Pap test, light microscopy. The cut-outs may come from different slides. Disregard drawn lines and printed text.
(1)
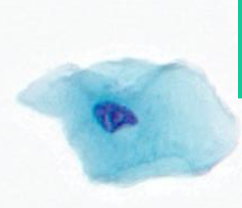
Seen here: intermediate squamous cell(s) (category: normal cellular component).
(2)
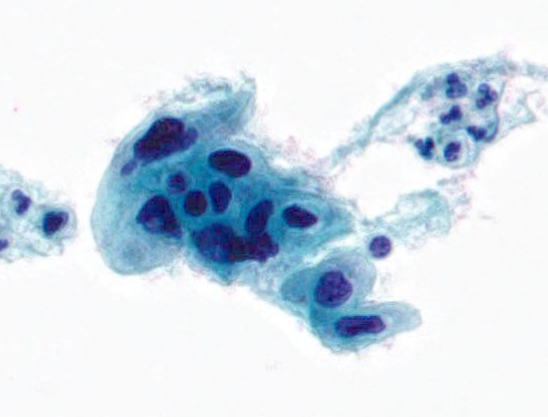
This shows high-grade squamous intraepithelial lesion (HSIL).
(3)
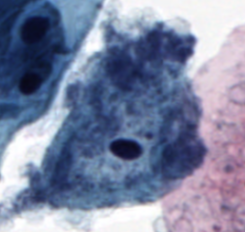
Gardnerella vaginalis (shift in flora suggestive of bacterial vaginosis). Category: organism.
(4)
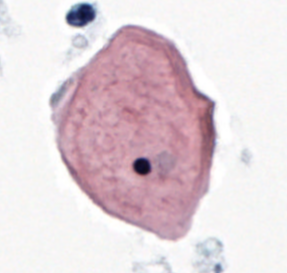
Seen here: superficial squamous cell(s) (category: normal cellular component).
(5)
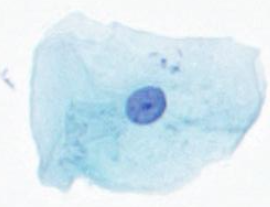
Intermediate squamous cell(s). Category: normal cellular component.